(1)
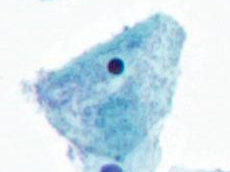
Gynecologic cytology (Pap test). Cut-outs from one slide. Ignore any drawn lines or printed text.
{"finding": "Gardnerella vaginalis", "category": "organism"}
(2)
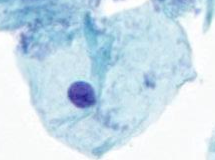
{"finding": "intermediate squamous cell(s)", "category": "normal cellular component"}
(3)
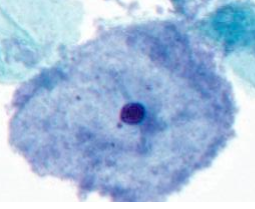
{"finding": "Gardnerella vaginalis", "category": "organism"}
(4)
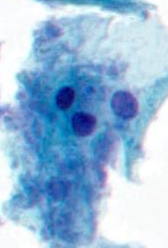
{"finding": "Gardnerella vaginalis", "category": "organism"}
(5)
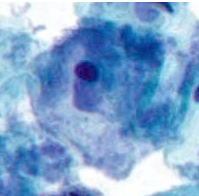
{"finding": "Gardnerella vaginalis", "category": "organism"}
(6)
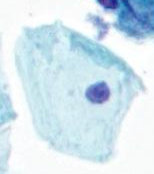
{"finding": "intermediate squamous cell(s)", "category": "normal cellular component"}